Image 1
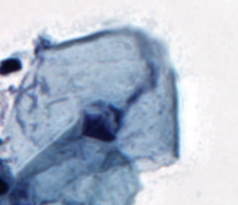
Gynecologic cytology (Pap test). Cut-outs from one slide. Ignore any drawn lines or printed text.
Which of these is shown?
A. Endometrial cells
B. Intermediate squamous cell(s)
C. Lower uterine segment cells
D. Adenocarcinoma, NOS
B. Intermediate squamous cell(s)
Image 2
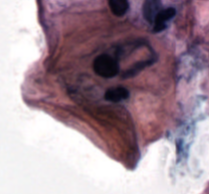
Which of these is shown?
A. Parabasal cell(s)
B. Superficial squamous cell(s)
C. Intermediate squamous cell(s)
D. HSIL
B. Superficial squamous cell(s)